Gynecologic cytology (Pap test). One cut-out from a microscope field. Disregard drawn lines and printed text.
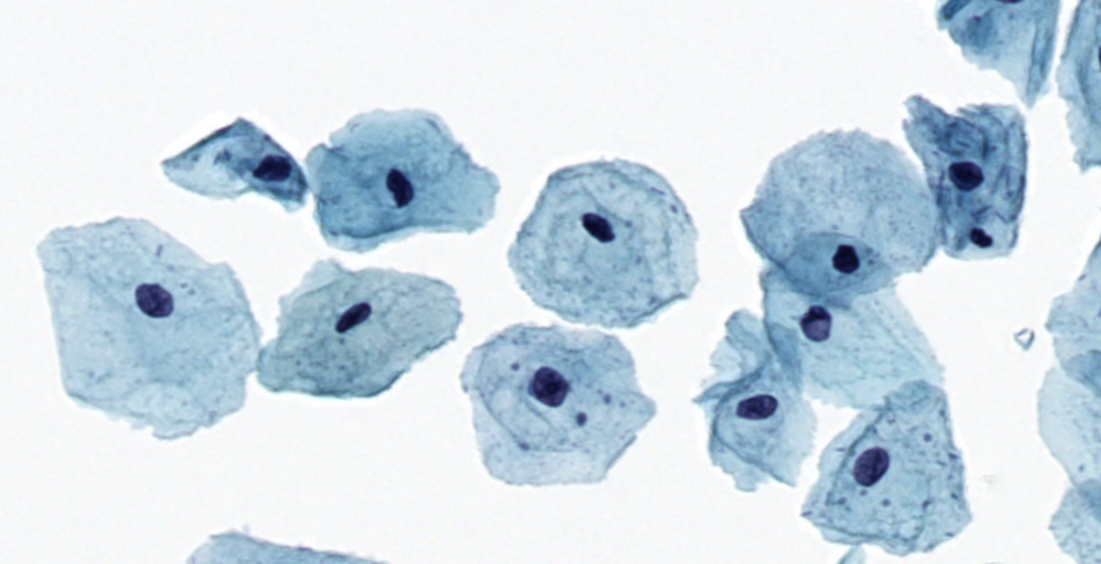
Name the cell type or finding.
Interpretation: intermediate squamous cell(s).